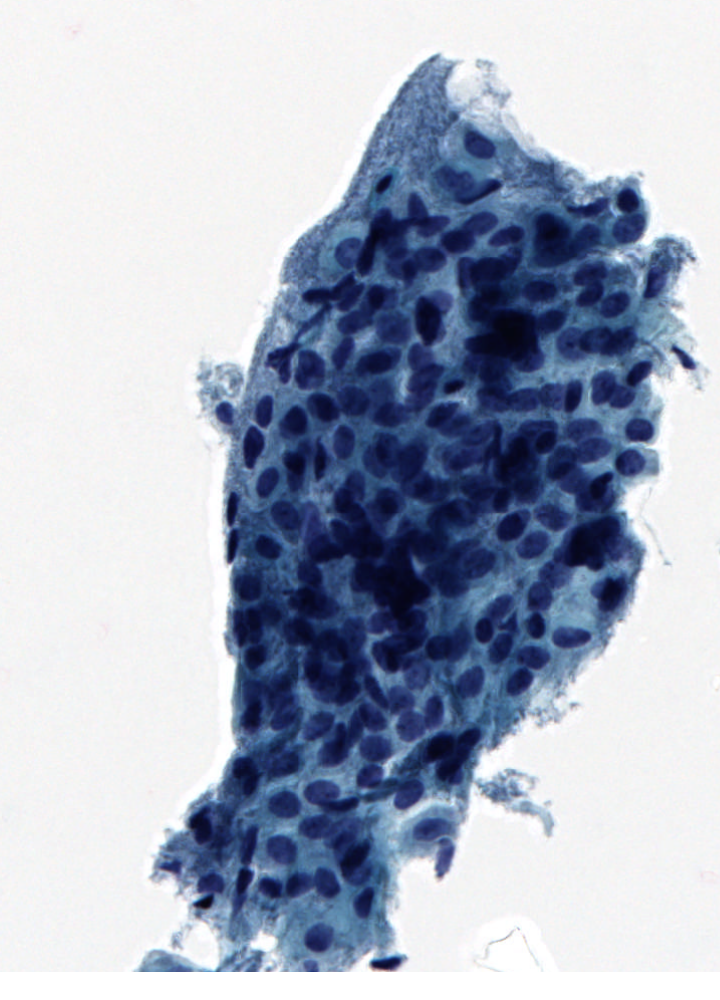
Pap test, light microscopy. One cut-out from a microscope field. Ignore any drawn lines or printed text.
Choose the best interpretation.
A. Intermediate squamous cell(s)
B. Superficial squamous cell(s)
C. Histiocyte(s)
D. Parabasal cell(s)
D. Parabasal cell(s)